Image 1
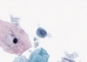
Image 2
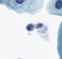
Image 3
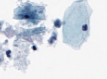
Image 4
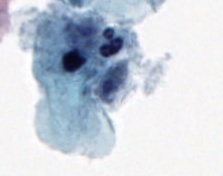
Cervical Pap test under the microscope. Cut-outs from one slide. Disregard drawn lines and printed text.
{"image_1": "Trichomonas vaginalis", "image_2": "Trichomonas vaginalis", "image_3": "Trichomonas vaginalis", "image_4": "Trichomonas vaginalis"}